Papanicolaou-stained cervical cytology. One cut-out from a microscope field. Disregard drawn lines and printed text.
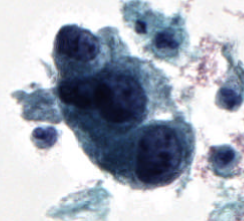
HSIL. Category: epithelial cell abnormality, squamous.